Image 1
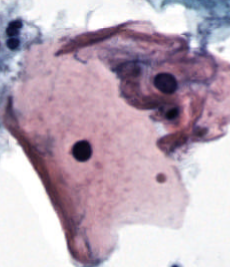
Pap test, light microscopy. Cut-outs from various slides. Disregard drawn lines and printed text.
Superficial squamous cell(s). Category: normal cellular component.
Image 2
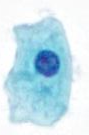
The finding here is intermediate squamous cell(s).
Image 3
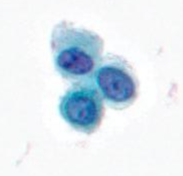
Seen here: high-grade squamous intraepithelial lesion (HSIL) (category: epithelial cell abnormality, squamous).
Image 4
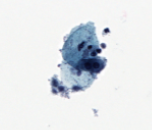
Read as Gardnerella vaginalis (shift in flora suggestive of bacterial vaginosis).
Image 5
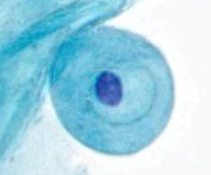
Intermediate squamous cell(s).
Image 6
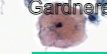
Read as Gardnerella vaginalis (shift in flora suggestive of bacterial vaginosis).
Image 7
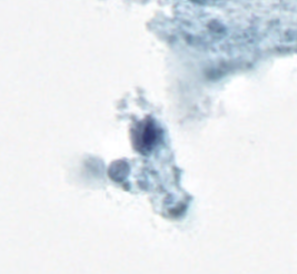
This shows Trichomonas vaginalis.
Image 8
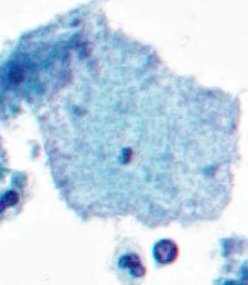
This shows Gardnerella vaginalis (shift in flora suggestive of bacterial vaginosis).